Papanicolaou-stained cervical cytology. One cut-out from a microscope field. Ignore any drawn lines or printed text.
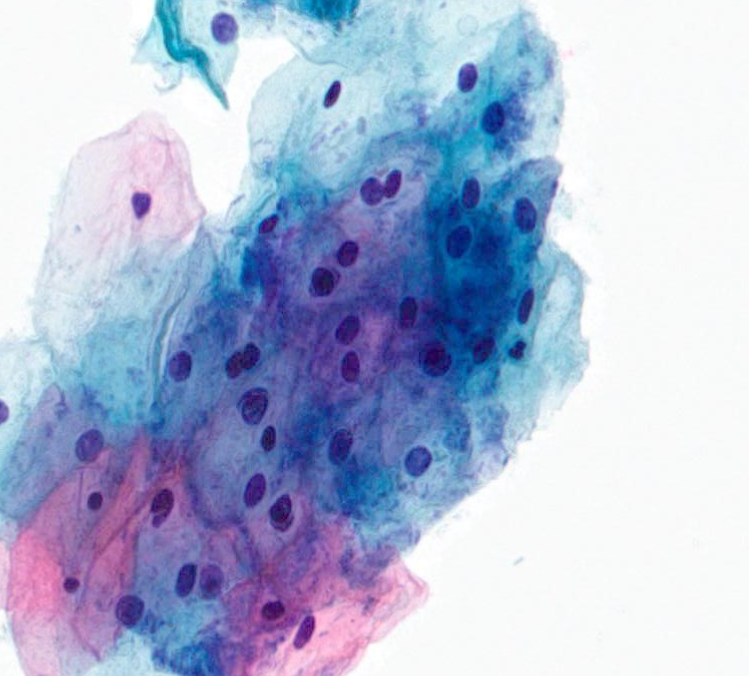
Interpretation: Gardnerella vaginalis.